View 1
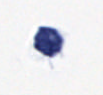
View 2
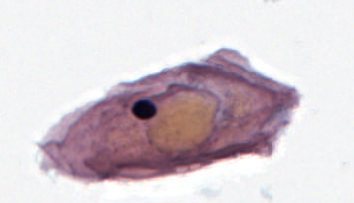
Cervical Pap test under the microscope.
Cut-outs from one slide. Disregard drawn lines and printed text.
View 1: lymphocyte(s)
View 2: keratotic change